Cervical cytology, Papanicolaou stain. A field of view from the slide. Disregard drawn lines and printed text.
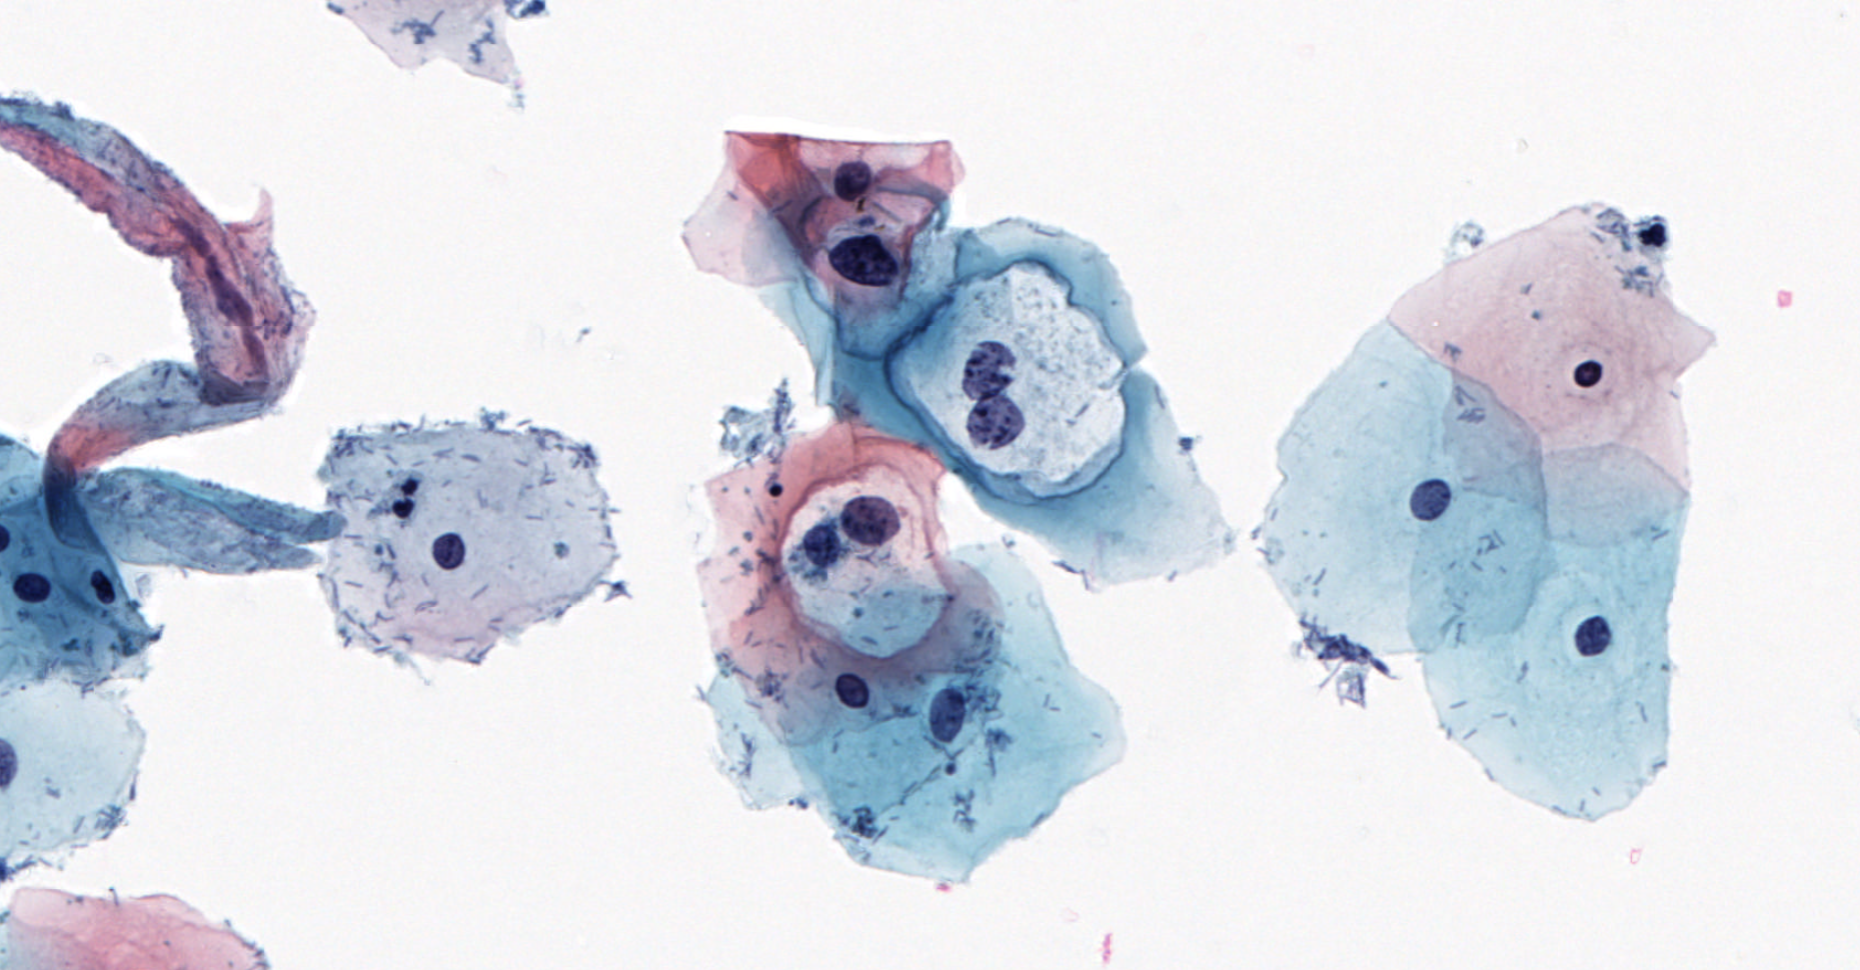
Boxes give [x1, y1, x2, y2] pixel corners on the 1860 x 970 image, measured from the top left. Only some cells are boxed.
- [4, 396, 210, 869]: intermediate squamous cell(s)
- [306, 377, 625, 705]: intermediate squamous cell(s)
- [1265, 213, 1788, 858]: intermediate squamous cell(s)